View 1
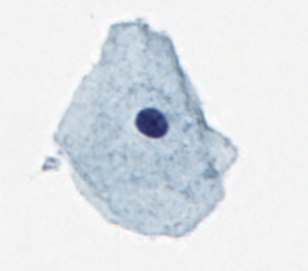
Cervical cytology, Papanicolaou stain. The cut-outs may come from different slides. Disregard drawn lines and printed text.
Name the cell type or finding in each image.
Superficial squamous cell(s). Category: normal cellular component.
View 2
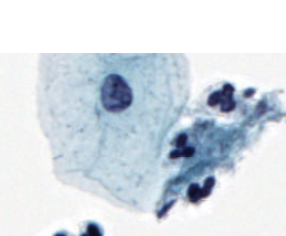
The finding here is intermediate squamous cell(s).
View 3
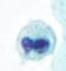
This shows neutrophil(s).
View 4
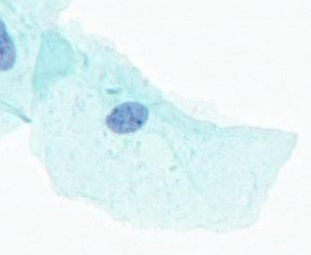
This shows intermediate squamous cell(s).
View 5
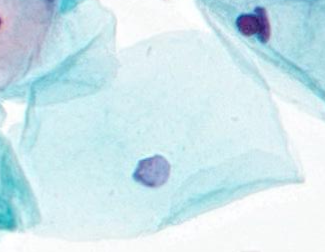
Interpretation: intermediate squamous cell(s).